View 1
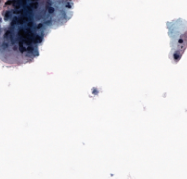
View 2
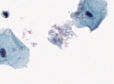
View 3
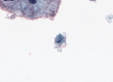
Gynecologic cytology (Pap test).
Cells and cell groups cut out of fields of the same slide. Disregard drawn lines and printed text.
View 1: Trichomonas vaginalis
View 2: Trichomonas vaginalis
View 3: Trichomonas vaginalis